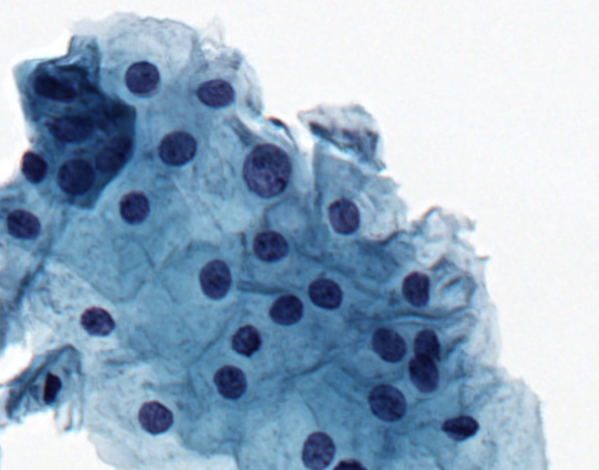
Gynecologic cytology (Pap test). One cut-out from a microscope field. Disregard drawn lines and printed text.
Finding: intermediate squamous cell(s)
Category: normal cellular component